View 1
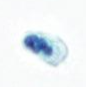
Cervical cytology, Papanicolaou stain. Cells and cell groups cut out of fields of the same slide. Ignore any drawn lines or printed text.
{"finding": "neutrophil(s)"}
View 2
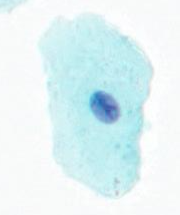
{"finding": "intermediate squamous cell(s)", "category": "normal cellular component"}
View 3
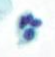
{"finding": "neutrophil(s)"}
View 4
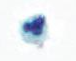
{"finding": "neutrophil(s)"}
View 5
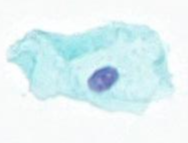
{"finding": "intermediate squamous cell(s)", "category": "normal cellular component"}
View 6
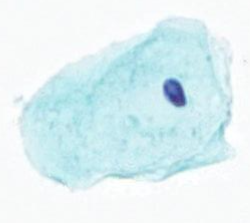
{"finding": "intermediate squamous cell(s)", "category": "normal cellular component"}